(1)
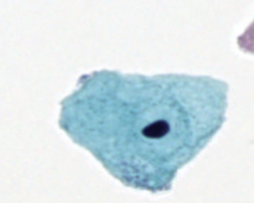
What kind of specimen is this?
Papanicolaou-stained cervical cytology.
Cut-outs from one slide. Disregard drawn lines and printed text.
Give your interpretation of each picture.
Seen here: superficial squamous cell(s) (category: normal cellular component).
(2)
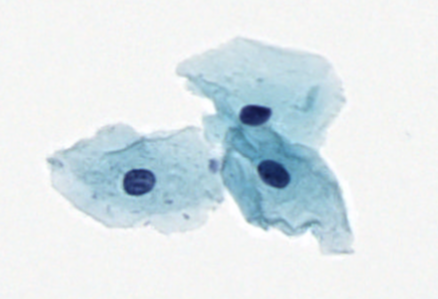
Interpretation: intermediate squamous cell(s).
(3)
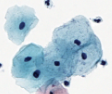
Seen here: superficial squamous cell(s) (category: normal cellular component).